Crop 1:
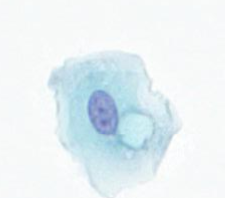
Pap test, light microscopy.
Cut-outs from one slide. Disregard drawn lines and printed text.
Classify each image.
Read as intermediate squamous cell(s).
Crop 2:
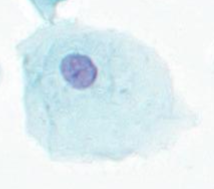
Intermediate squamous cell(s). Category: normal cellular component.
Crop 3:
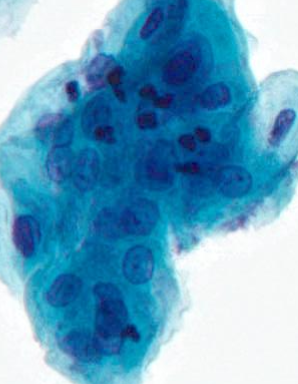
Read as squamous metaplasia.
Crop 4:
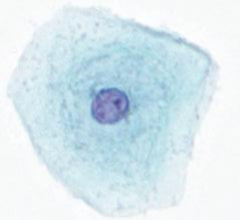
The finding here is intermediate squamous cell(s).